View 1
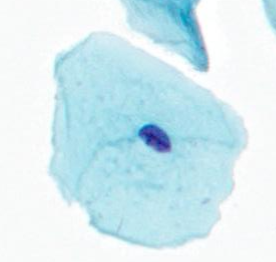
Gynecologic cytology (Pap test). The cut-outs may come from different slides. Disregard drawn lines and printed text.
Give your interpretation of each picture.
The finding here is intermediate squamous cell(s).
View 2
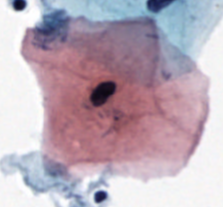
Read as superficial squamous cell(s).
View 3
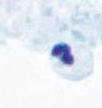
Read as neutrophil(s).
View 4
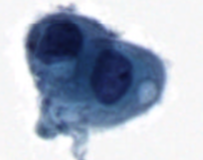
The finding here is parabasal cell(s).